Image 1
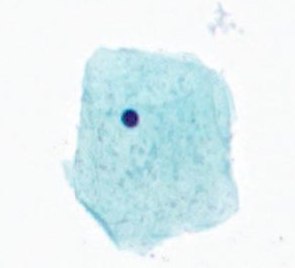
Papanicolaou-stained cervical cytology.
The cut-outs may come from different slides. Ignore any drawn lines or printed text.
Finding: superficial squamous cell(s)
Category: normal cellular component
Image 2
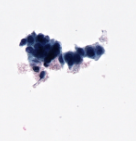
Finding: atypical squamous cells, cannot exclude HSIL (ASC-H)
Category: epithelial cell abnormality, squamous